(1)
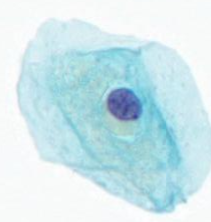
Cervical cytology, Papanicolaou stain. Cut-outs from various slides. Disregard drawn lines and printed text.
Interpretation: intermediate squamous cell(s).
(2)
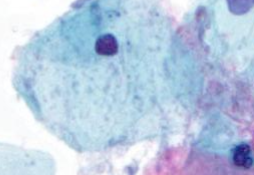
Interpretation: superficial squamous cell(s).
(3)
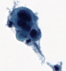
This shows high-grade squamous intraepithelial lesion (HSIL).
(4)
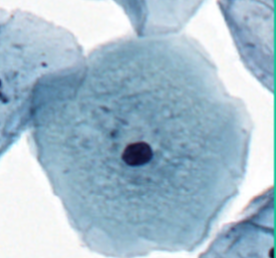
Intermediate squamous cell(s). Category: normal cellular component.